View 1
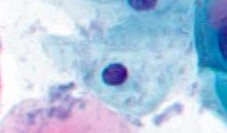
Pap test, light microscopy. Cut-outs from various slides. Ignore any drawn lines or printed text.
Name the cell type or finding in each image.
Interpretation: superficial squamous cell(s).
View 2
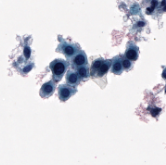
Interpretation: squamous cell carcinoma (SCC).
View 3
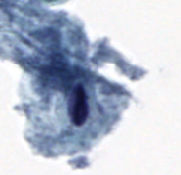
This shows shift in flora suggestive of bacterial vaginosis.
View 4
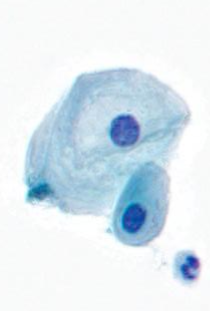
Intermediate squamous cell(s).
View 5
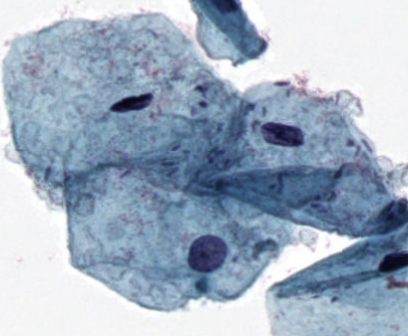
The finding here is intermediate squamous cell(s).